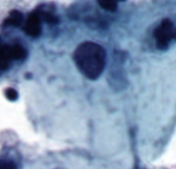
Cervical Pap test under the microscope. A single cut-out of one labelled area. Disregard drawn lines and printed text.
This shows superficial squamous cell(s).